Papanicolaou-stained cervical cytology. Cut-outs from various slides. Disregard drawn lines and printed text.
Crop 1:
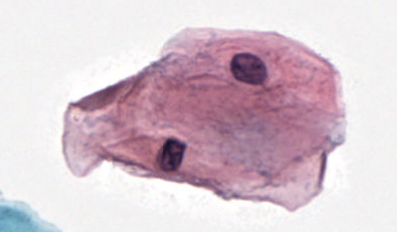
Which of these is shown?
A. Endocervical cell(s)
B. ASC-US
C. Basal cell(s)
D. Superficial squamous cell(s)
D. Superficial squamous cell(s)
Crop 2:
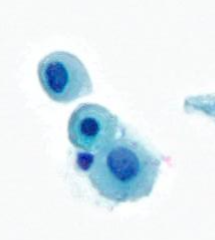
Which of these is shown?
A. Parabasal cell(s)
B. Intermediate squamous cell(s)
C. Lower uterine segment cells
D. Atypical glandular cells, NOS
A. Parabasal cell(s)
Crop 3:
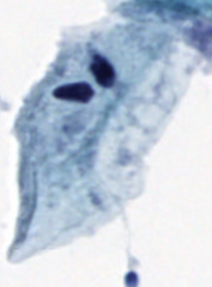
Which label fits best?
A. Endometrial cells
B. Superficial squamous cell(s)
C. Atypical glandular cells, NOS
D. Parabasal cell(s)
B. Superficial squamous cell(s)